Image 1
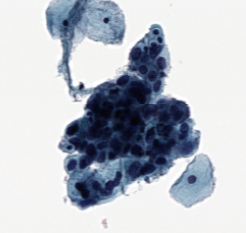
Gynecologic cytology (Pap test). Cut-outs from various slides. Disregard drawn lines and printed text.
{"finding": "HSIL", "category": "epithelial cell abnormality, squamous"}
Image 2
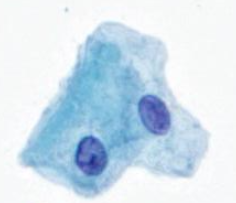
{"finding": "intermediate squamous cell(s)", "category": "normal cellular component"}
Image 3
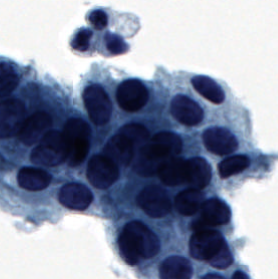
{"finding": "ASC-H", "category": "epithelial cell abnormality, squamous"}
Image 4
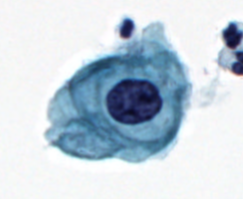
{"finding": "LSIL", "category": "epithelial cell abnormality, squamous"}
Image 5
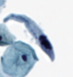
{"finding": "HSIL", "category": "epithelial cell abnormality, squamous"}